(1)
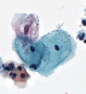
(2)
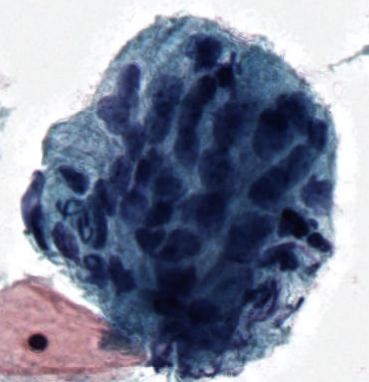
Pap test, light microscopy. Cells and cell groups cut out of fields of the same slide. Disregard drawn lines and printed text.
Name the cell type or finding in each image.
Image 1: superficial squamous cell(s)
Image 2: endocervical cell(s)